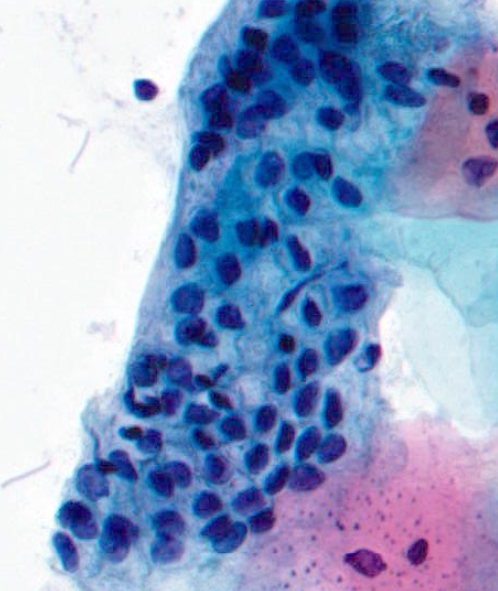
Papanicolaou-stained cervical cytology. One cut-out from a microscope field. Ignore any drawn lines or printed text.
Endocervical glandular cell(s). Category: normal cellular component.